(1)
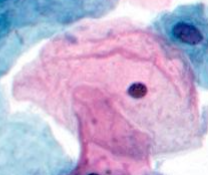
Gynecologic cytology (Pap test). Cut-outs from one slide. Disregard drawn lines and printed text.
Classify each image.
Seen here: superficial squamous cell(s) (category: normal cellular component).
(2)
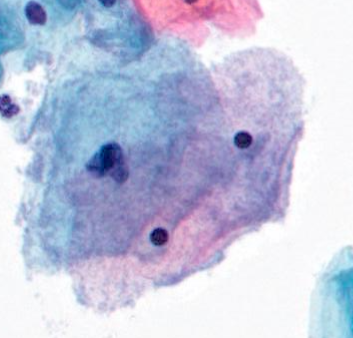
Shift in flora suggestive of bacterial vaginosis.
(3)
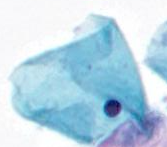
Interpretation: superficial squamous cell(s).
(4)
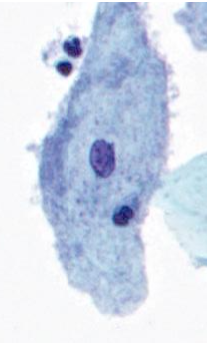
Shift in flora suggestive of bacterial vaginosis.
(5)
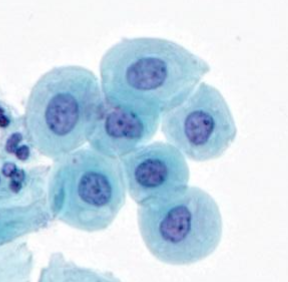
The finding here is squamous metaplasia.
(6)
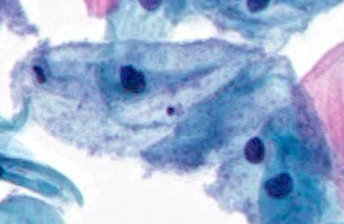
Shift in flora suggestive of bacterial vaginosis.
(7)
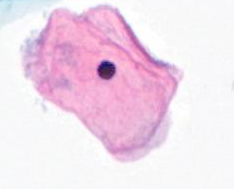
Superficial squamous cell(s).
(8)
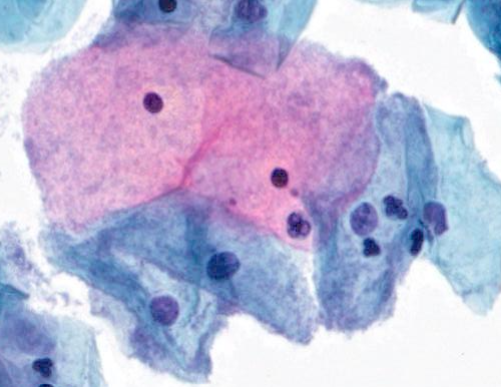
Shift in flora suggestive of bacterial vaginosis.